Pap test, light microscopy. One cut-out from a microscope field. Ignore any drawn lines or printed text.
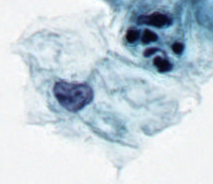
Finding: intermediate squamous cell(s)
Category: normal cellular component